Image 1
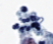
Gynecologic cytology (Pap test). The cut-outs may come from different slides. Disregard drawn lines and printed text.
Finding: neutrophil(s)
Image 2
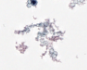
Finding: fungal organisms morphologically consistent with Candida spp.
Category: organism